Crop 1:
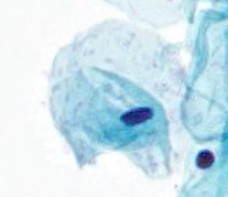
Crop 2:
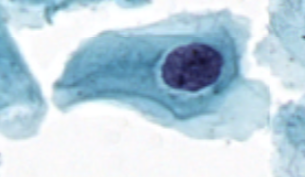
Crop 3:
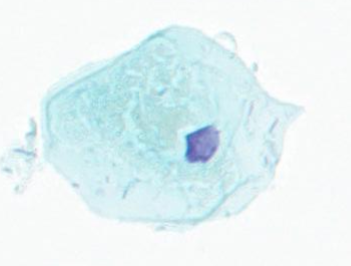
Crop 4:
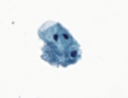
Pap test, light microscopy.
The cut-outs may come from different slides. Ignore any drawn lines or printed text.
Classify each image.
Crop 1: superficial squamous cell(s)
Crop 2: ASC-US
Crop 3: intermediate squamous cell(s)
Crop 4: intermediate squamous cell(s)